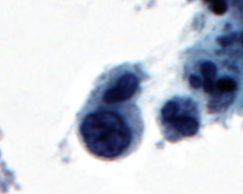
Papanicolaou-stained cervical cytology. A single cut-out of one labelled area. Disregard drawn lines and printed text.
The finding here is ASC-H.